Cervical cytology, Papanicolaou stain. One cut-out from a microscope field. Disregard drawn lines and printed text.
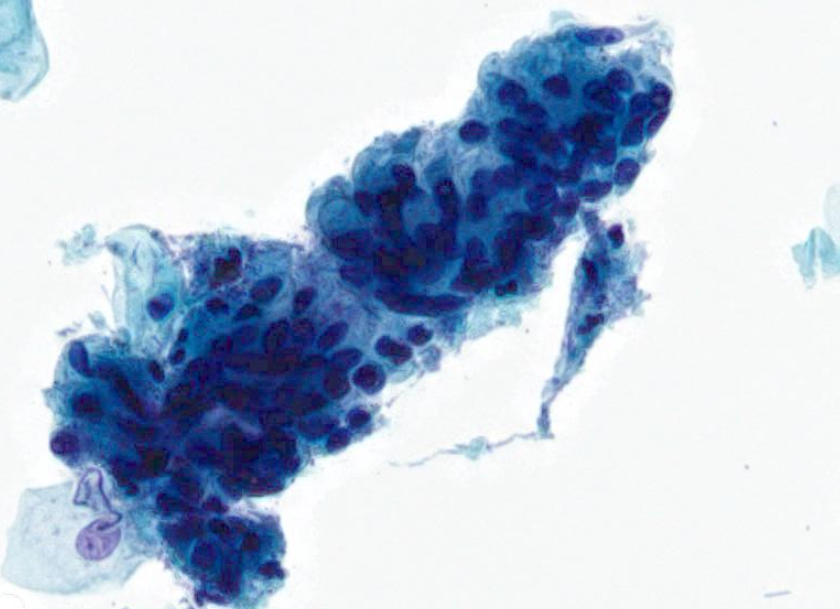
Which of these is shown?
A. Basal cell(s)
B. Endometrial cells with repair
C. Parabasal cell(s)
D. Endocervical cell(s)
D. Endocervical cell(s)